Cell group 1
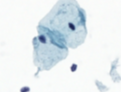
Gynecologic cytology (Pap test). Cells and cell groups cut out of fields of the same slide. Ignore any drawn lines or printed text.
{"finding": "superficial squamous cell(s)", "category": "normal cellular component"}
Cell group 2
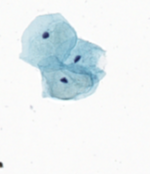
{"finding": "superficial squamous cell(s)", "category": "normal cellular component"}
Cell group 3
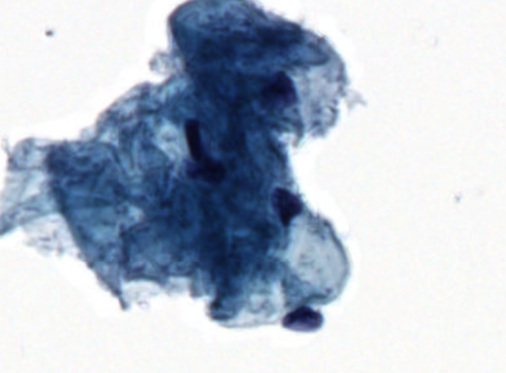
{"finding": "Gardnerella vaginalis", "category": "organism"}
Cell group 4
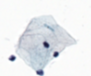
{"finding": "superficial squamous cell(s)", "category": "normal cellular component"}
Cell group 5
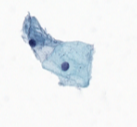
{"finding": "intermediate squamous cell(s)", "category": "normal cellular component"}
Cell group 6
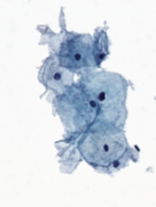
{"finding": "Gardnerella vaginalis", "category": "organism"}
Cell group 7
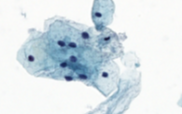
{"finding": "Gardnerella vaginalis", "category": "organism"}
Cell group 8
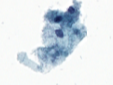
{"finding": "Gardnerella vaginalis", "category": "organism"}